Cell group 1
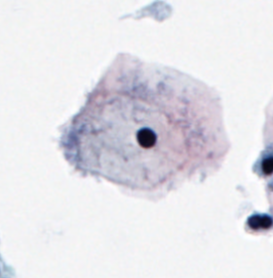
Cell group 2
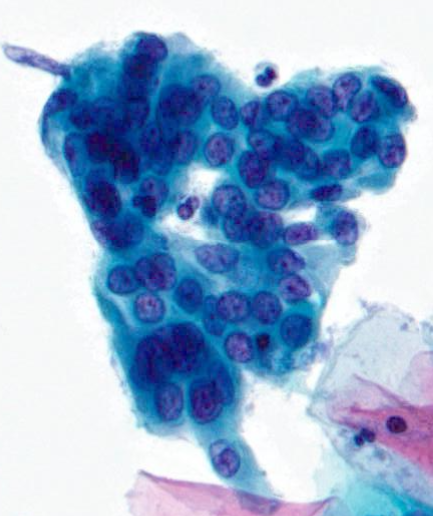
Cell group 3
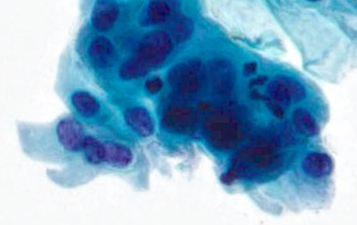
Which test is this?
Pap test, light microscopy.
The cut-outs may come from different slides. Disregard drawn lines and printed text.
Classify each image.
Cell group 1: superficial squamous cell(s)
Cell group 2: endocervical glandular cell(s)
Cell group 3: atypical squamous cells, cannot exclude HSIL (ASC-H)